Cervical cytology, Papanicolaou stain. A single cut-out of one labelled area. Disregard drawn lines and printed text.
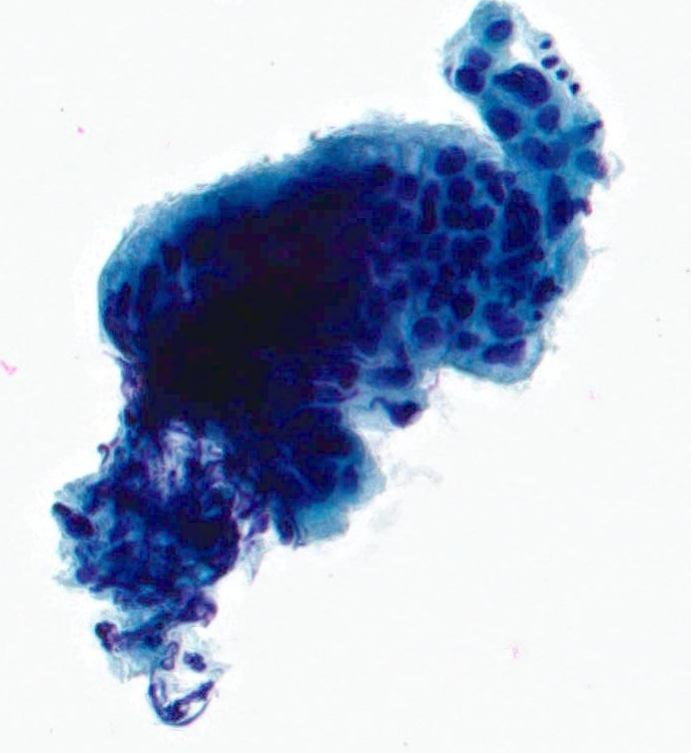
{"finding": "adenocarcinoma in situ", "category": "epithelial cell abnormality, glandular"}